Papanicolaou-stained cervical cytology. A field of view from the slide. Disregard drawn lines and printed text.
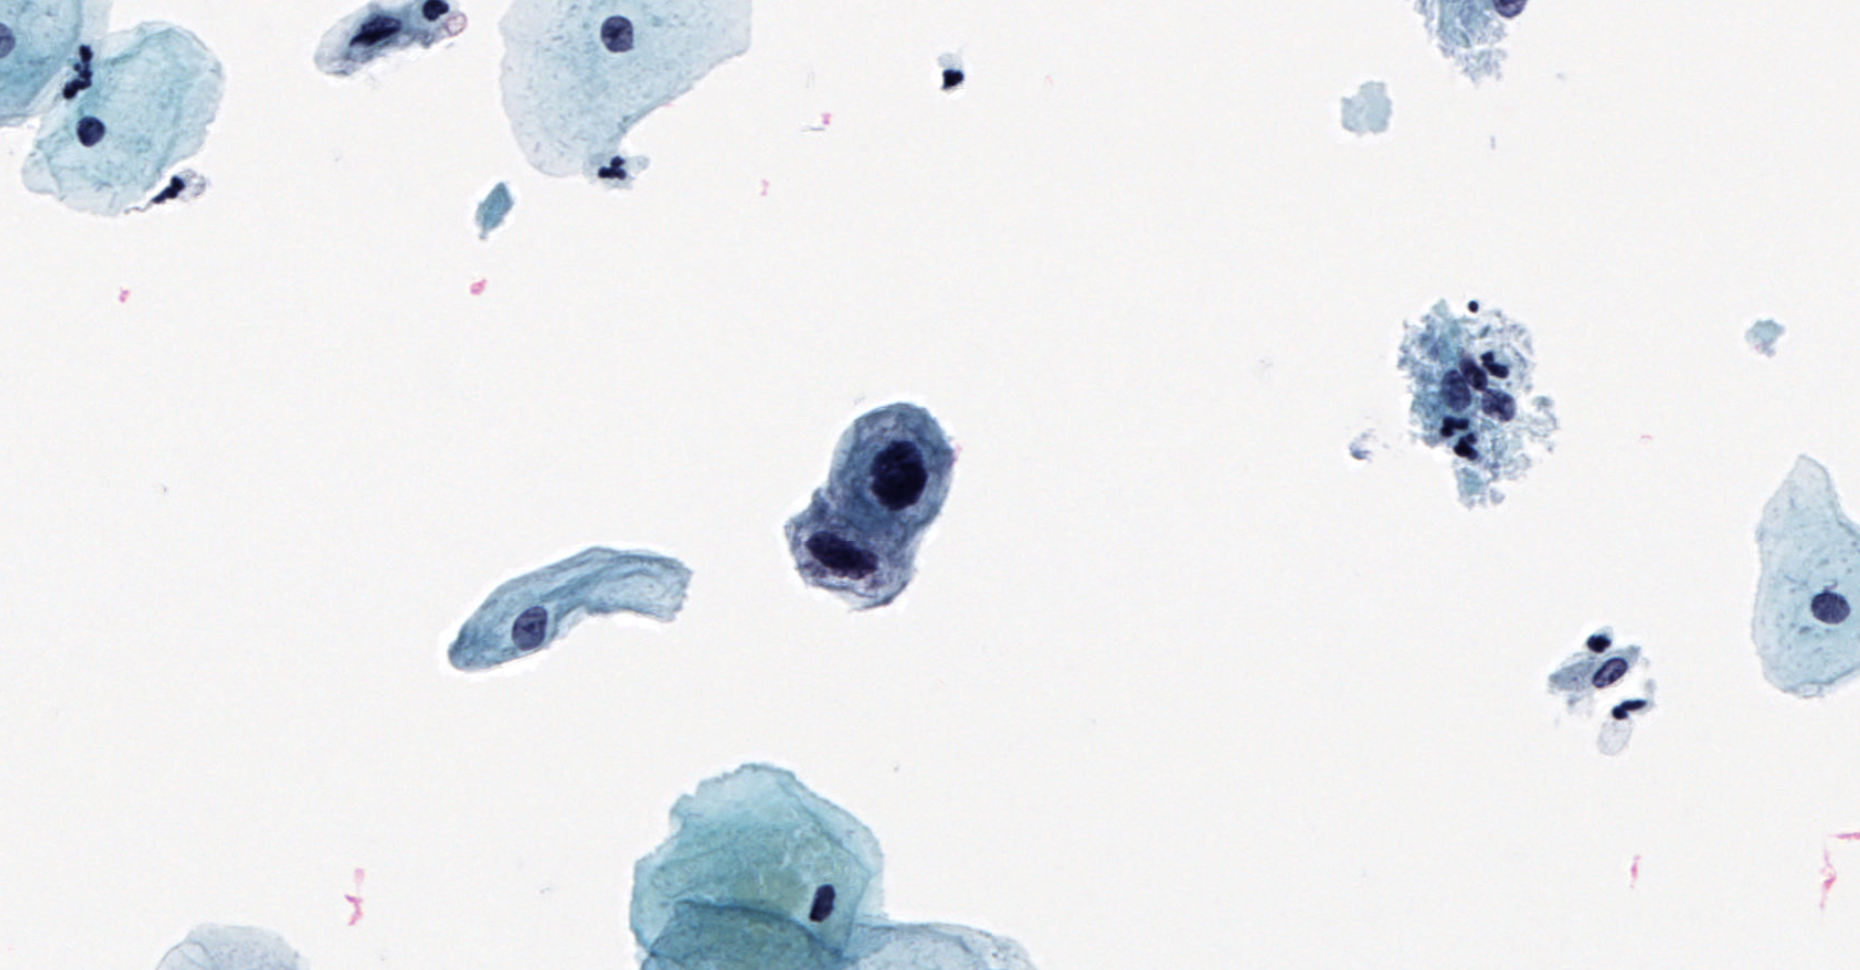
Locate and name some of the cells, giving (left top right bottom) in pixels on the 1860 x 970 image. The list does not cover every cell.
1. Intermediate squamous cell(s): (0 0 332 252)
2. Intermediate squamous cell(s): (369 469 701 718)
3. Superficial squamous cell(s): (618 757 1003 970)
4. ASC-H: (717 375 1007 659)
5. Intermediate squamous cell(s): (1648 425 1860 790)